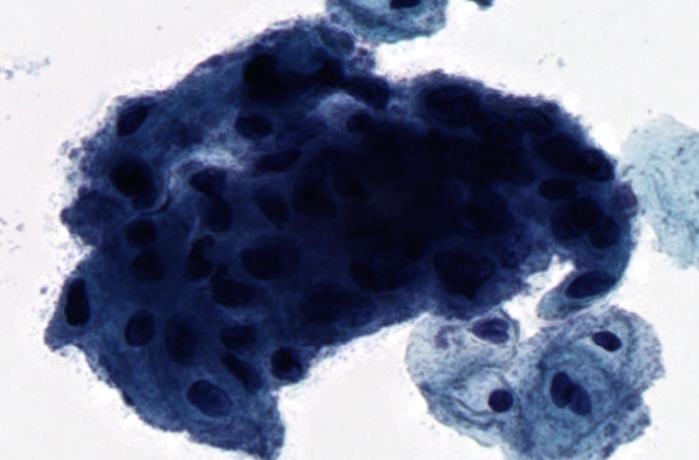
Pap test, light microscopy.
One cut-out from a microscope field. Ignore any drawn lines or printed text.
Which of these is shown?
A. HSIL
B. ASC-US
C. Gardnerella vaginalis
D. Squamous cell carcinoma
A. HSIL